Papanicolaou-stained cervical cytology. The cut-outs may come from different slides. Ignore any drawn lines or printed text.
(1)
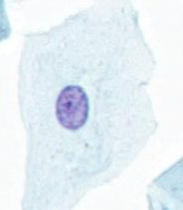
{"finding": "intermediate squamous cell(s)", "category": "normal cellular component"}
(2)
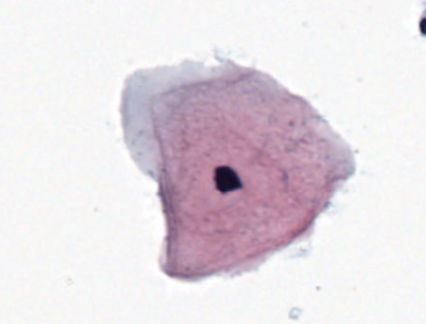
{"finding": "superficial squamous cell(s)", "category": "normal cellular component"}
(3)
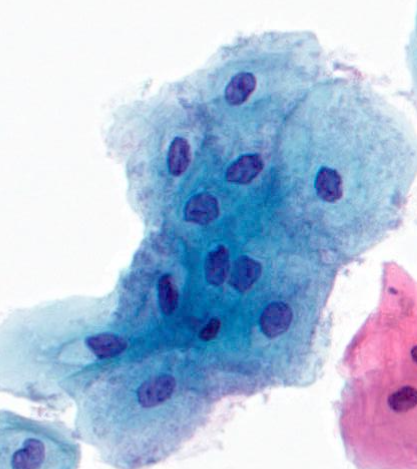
{"finding": "ASC-US", "category": "epithelial cell abnormality, squamous"}
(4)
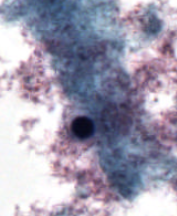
{"finding": "intermediate squamous cell(s)", "category": "normal cellular component"}
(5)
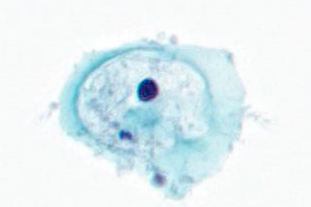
{"finding": "ASC-US", "category": "epithelial cell abnormality, squamous"}
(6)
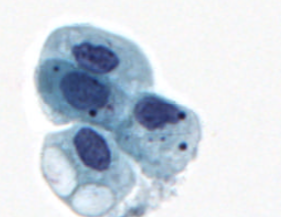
{"finding": "squamous metaplasia", "category": "non-neoplastic finding"}